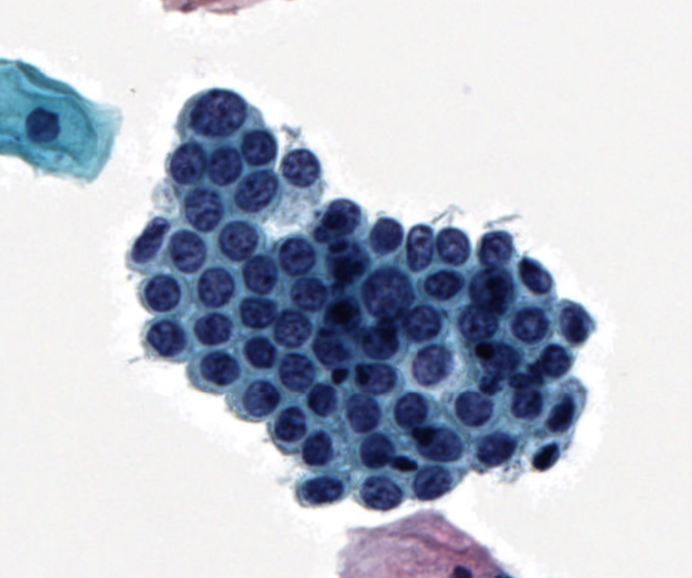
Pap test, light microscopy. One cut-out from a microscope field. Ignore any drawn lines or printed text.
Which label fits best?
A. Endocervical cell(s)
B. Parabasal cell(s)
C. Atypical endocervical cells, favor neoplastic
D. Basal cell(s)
A. Endocervical cell(s)